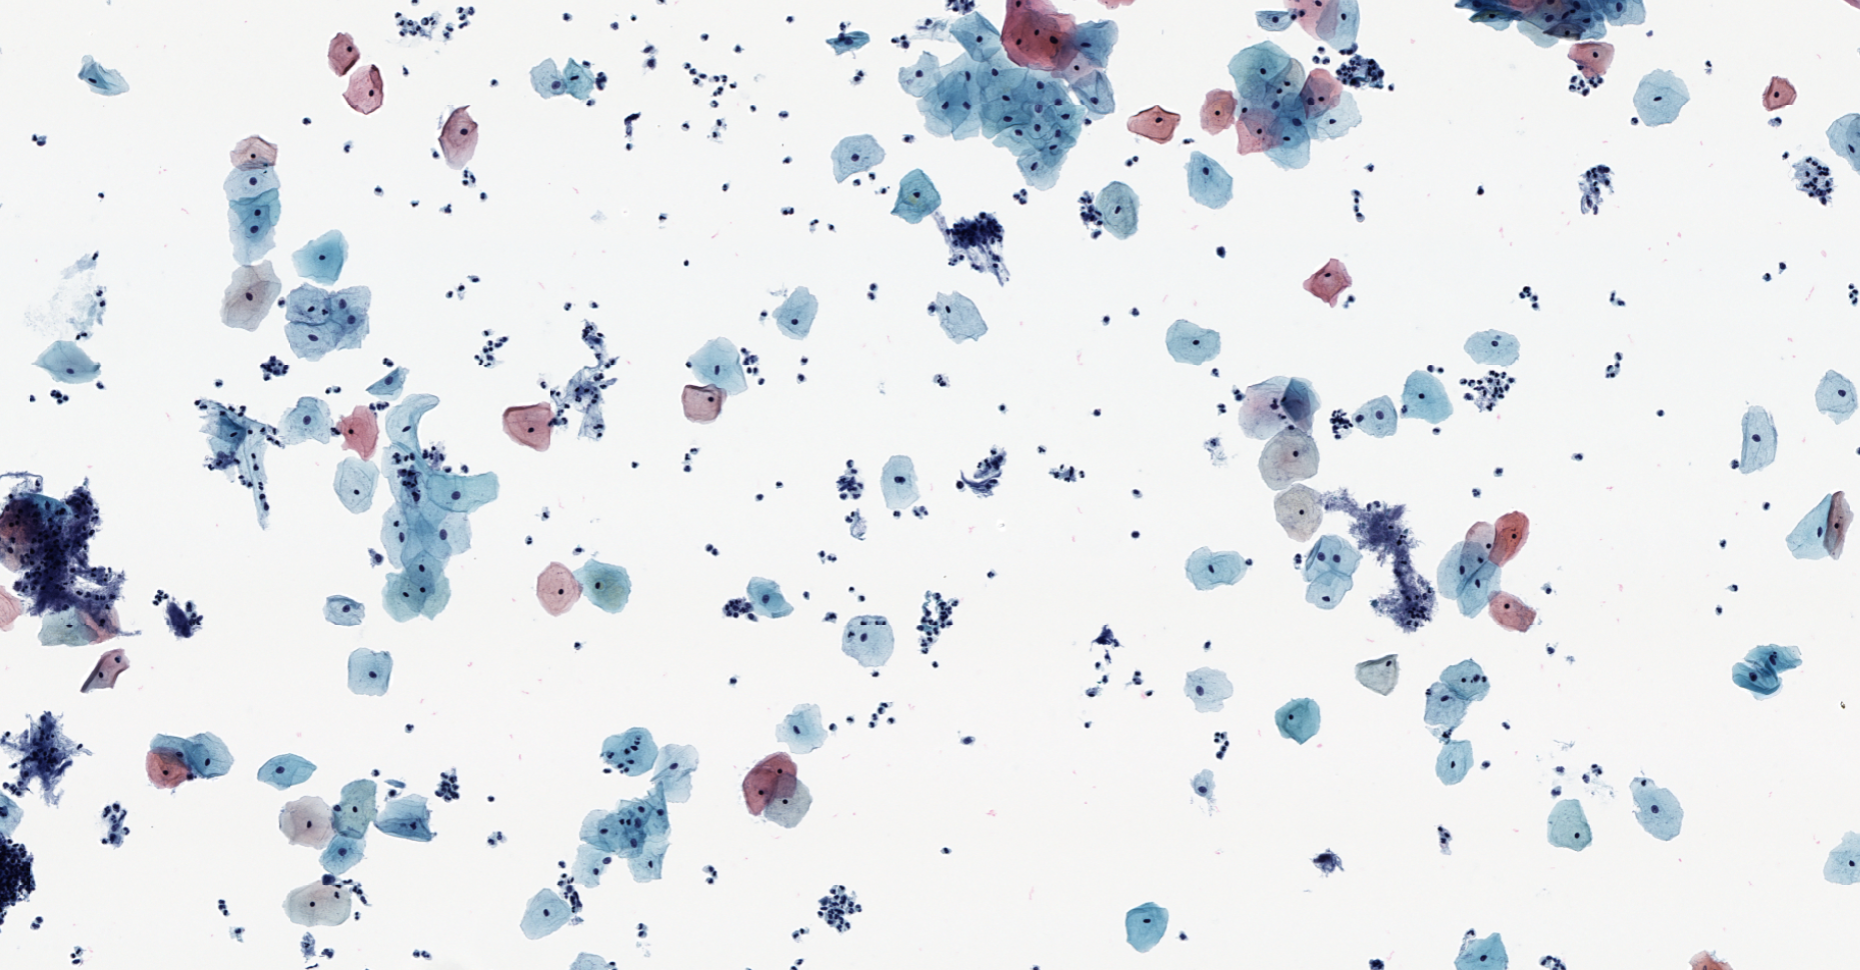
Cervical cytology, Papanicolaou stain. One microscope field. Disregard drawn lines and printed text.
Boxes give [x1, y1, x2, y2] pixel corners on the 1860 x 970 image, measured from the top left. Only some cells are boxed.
Intermediate squamous cell(s) at [835, 421, 970, 539]